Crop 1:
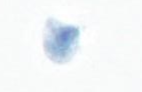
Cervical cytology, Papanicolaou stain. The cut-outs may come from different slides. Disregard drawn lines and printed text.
Seen here: Trichomonas vaginalis (category: organism).
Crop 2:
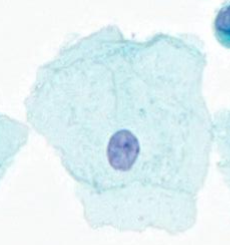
Intermediate squamous cell(s). Category: normal cellular component.
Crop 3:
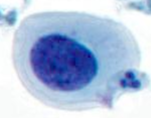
This shows ASC-H.
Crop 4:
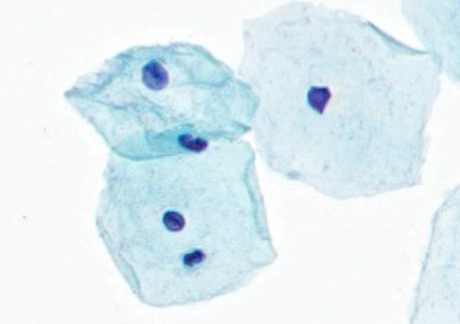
Intermediate squamous cell(s).
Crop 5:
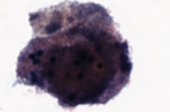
Interpretation: Gardnerella vaginalis.